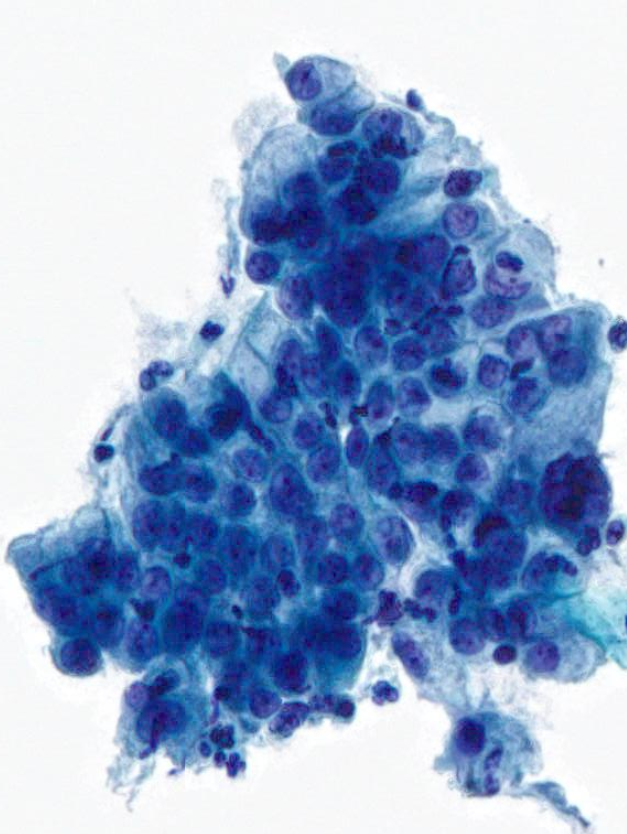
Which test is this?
Pap test, light microscopy.
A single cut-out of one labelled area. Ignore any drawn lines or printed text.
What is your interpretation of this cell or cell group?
Seen here: endocervical cell(s) (category: normal cellular component).